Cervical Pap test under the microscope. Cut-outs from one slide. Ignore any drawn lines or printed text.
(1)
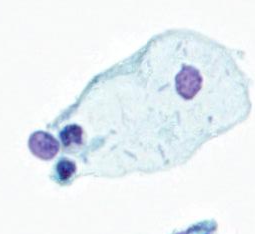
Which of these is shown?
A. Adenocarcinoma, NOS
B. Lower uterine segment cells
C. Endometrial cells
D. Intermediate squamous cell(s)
D. Intermediate squamous cell(s)
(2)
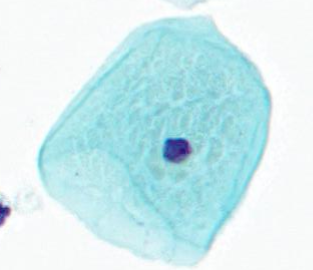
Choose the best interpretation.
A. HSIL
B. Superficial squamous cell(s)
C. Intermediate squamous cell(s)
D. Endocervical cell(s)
B. Superficial squamous cell(s)
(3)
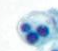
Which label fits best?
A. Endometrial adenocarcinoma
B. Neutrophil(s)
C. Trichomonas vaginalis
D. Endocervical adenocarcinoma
B. Neutrophil(s)